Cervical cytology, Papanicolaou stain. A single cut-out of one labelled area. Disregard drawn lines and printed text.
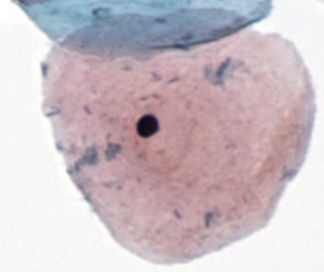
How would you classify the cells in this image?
This shows superficial squamous cell(s).